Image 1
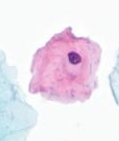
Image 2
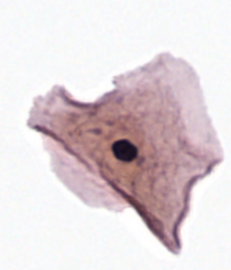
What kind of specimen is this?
Gynecologic cytology (Pap test).
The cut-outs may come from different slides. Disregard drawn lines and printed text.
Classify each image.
Image 1: superficial squamous cell(s)
Image 2: superficial squamous cell(s)